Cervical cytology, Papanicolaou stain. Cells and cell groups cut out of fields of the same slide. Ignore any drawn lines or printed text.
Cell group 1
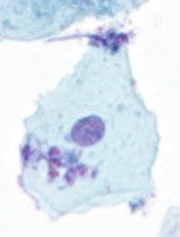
Read as intermediate squamous cell(s).
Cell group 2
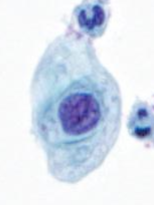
Read as ASC-US.
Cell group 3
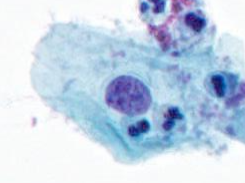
This shows ASC-US.
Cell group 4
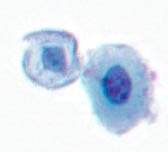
Interpretation: squamous metaplasia.